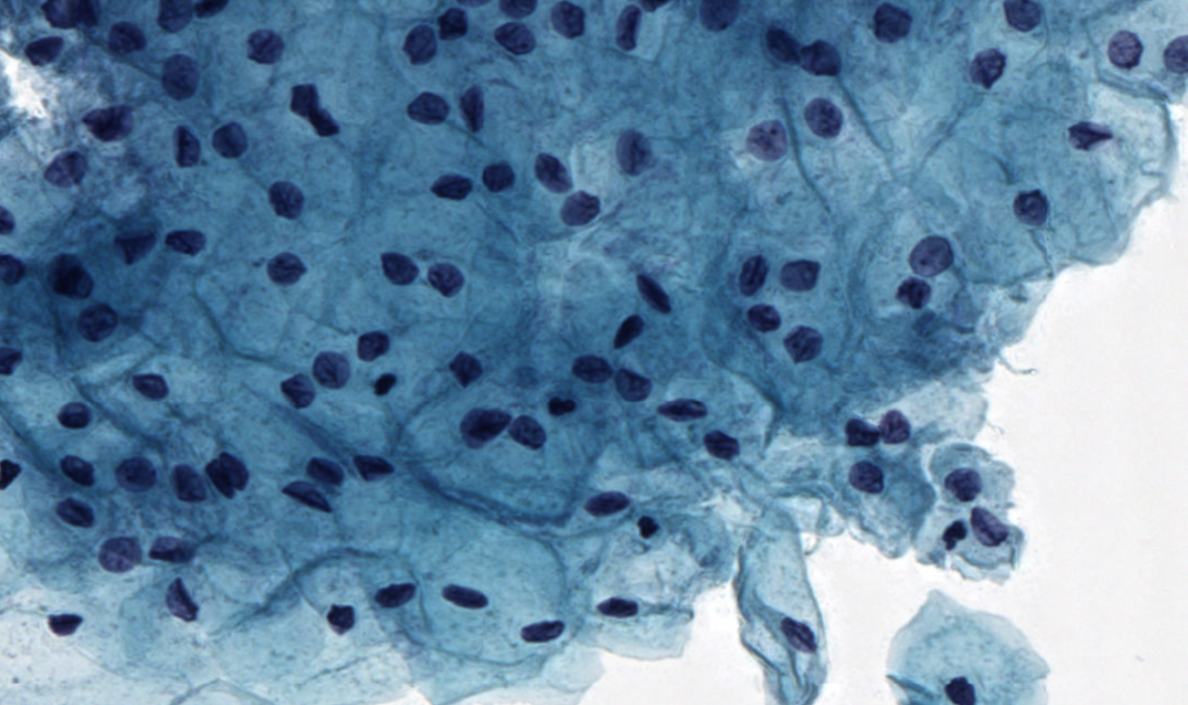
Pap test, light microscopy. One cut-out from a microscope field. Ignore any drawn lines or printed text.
Interpretation: intermediate squamous cell(s).